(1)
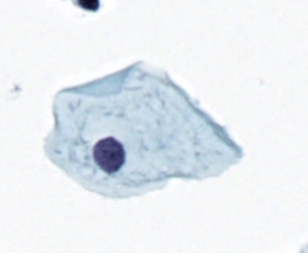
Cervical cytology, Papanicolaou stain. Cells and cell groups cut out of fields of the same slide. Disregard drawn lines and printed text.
Seen here: intermediate squamous cell(s) (category: normal cellular component).
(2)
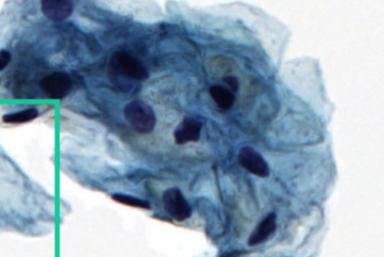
This shows ASC-US.
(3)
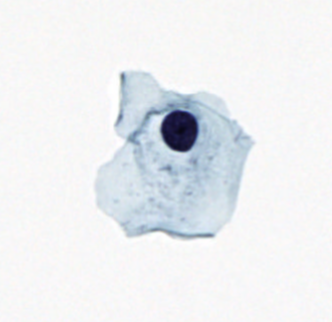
This shows ASC-US.
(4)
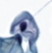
Seen here: LSIL (category: epithelial cell abnormality, squamous).
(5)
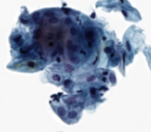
Seen here: ASC-US (category: epithelial cell abnormality, squamous).
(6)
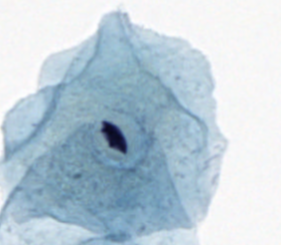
Seen here: superficial squamous cell(s) (category: normal cellular component).